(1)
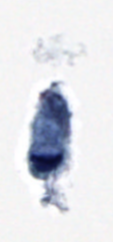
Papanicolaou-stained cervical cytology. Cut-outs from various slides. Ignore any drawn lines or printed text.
Endocervical cell(s).
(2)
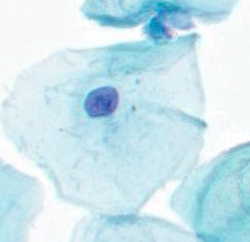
The finding here is intermediate squamous cell(s).
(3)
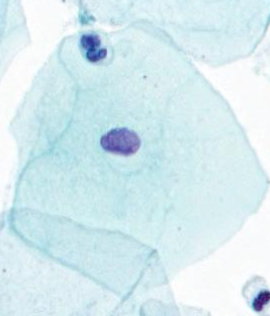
Intermediate squamous cell(s). Category: normal cellular component.
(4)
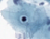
The finding here is squamous cell(s) with repair.
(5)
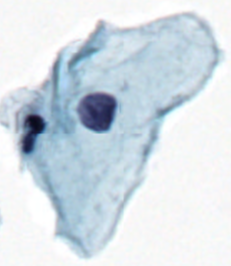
Seen here: intermediate squamous cell(s) (category: normal cellular component).
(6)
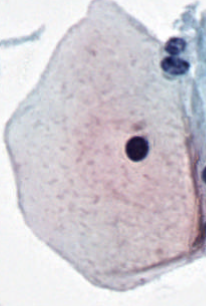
This shows superficial squamous cell(s).
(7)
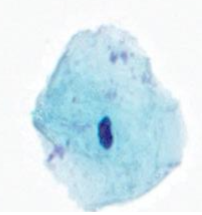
Interpretation: superficial squamous cell(s).
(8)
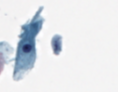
This shows Trichomonas vaginalis.